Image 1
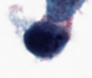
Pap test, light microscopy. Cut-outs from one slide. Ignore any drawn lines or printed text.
{"finding": "HSV-infected cell(s)", "category": "organism"}
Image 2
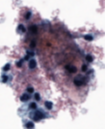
{"finding": "Gardnerella vaginalis", "category": "organism"}
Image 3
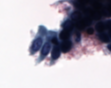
{"finding": "endocervical cell(s)", "category": "normal cellular component"}
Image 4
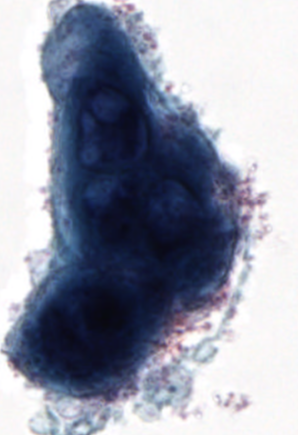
{"finding": "HSV-infected cell(s)", "category": "organism"}
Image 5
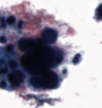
{"finding": "HSV-infected cell(s)", "category": "organism"}